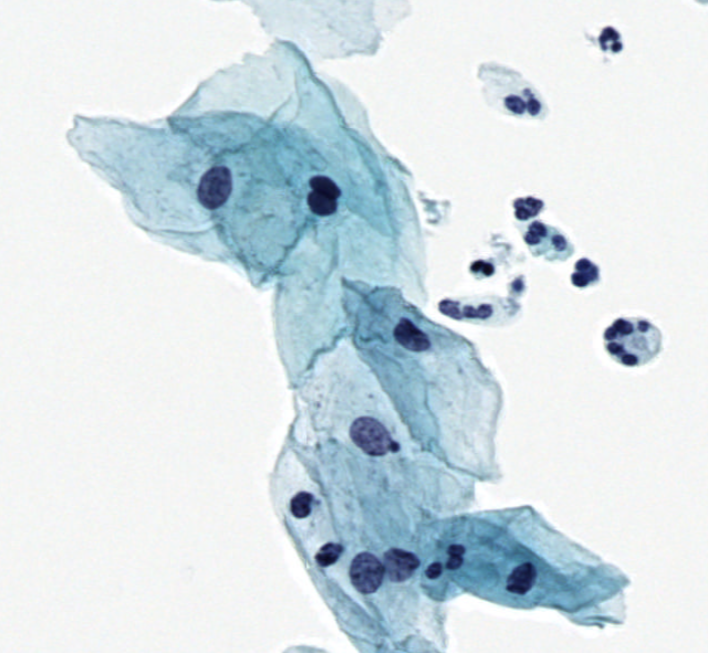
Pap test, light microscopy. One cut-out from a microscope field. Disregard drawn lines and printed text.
Read as intermediate squamous cell(s).